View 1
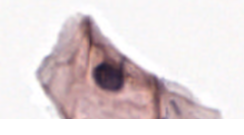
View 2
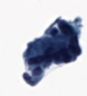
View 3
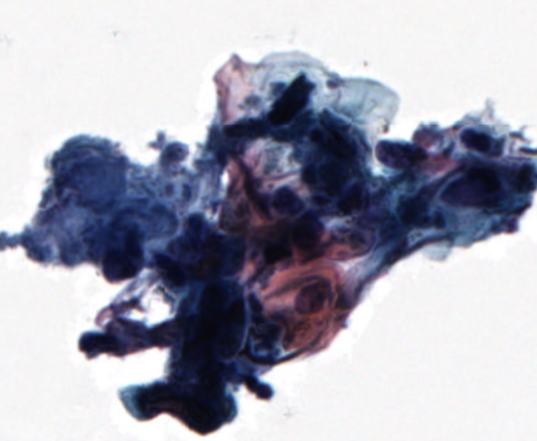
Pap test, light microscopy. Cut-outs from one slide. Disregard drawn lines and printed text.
{"view_1": "superficial squamous cell(s)", "view_2": "endocervical cell(s)", "view_3": "ASC-US"}